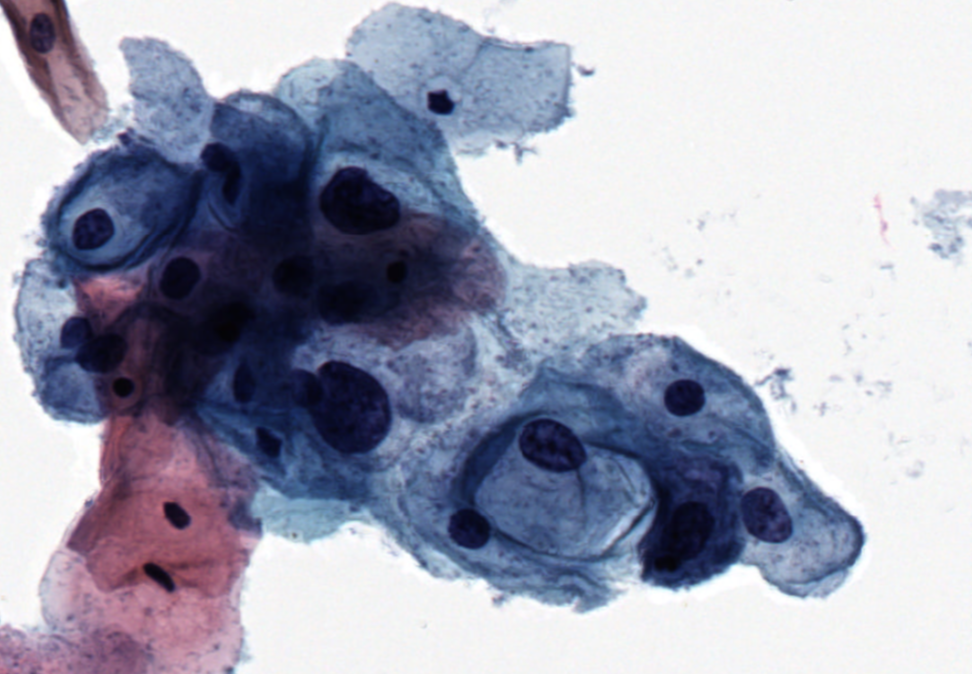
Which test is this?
Gynecologic cytology (Pap test).
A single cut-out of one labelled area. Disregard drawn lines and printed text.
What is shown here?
Read as low-grade squamous intraepithelial lesion (LSIL).